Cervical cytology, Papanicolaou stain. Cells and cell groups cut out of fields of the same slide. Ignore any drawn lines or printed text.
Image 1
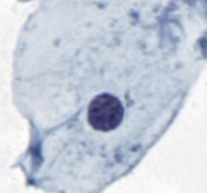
Read as intermediate squamous cell(s).
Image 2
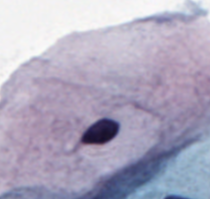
This shows superficial squamous cell(s).
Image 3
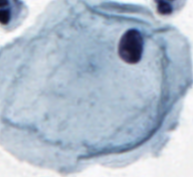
Interpretation: superficial squamous cell(s).
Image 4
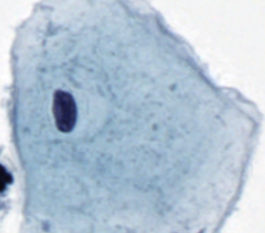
Superficial squamous cell(s). Category: normal cellular component.
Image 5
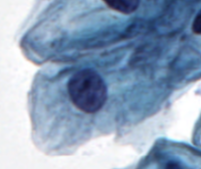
Seen here: intermediate squamous cell(s) (category: normal cellular component).